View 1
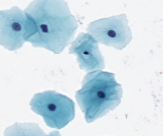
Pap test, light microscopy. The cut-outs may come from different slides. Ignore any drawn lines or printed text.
Interpretation: intermediate squamous cell(s).
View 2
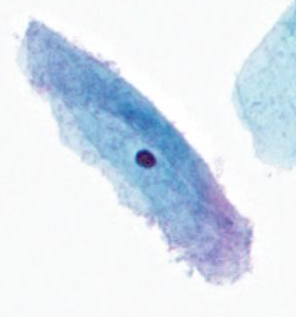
Seen here: Gardnerella vaginalis (shift in flora suggestive of bacterial vaginosis) (category: organism).
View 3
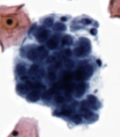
Interpretation: endocervical cell(s).
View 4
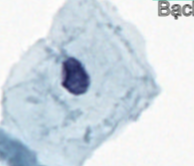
Read as intermediate squamous cell(s).
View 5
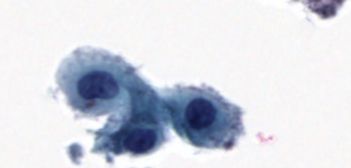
Squamous metaplasia.
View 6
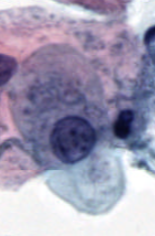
Interpretation: intermediate squamous cell(s).